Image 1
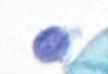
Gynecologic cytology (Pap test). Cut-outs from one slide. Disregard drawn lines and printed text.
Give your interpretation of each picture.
This shows lymphocyte(s).
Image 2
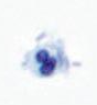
The finding here is polymorphonuclear neutrophil(s).
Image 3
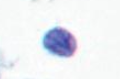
Lymphocyte(s).
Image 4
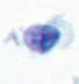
Read as lymphocyte(s).
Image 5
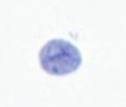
The finding here is lymphocyte(s).